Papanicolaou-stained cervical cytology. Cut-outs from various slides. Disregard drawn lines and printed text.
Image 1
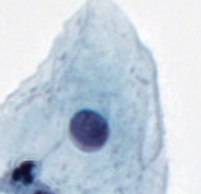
Finding: intermediate squamous cell(s)
Category: normal cellular component
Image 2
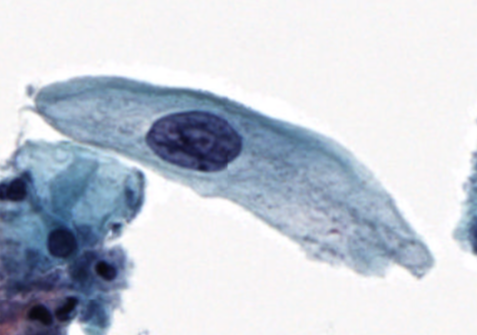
Finding: squamous metaplasia
Category: non-neoplastic finding
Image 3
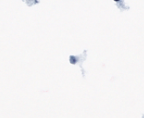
Finding: Trichomonas vaginalis
Category: organism
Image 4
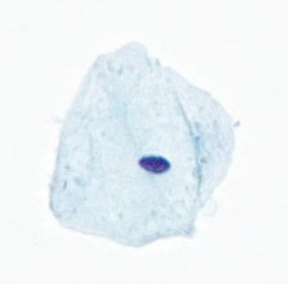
Finding: superficial squamous cell(s)
Category: normal cellular component
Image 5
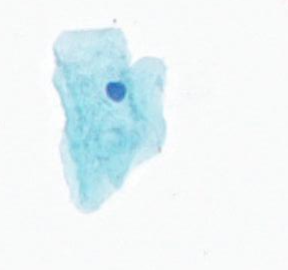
Finding: intermediate squamous cell(s)
Category: normal cellular component
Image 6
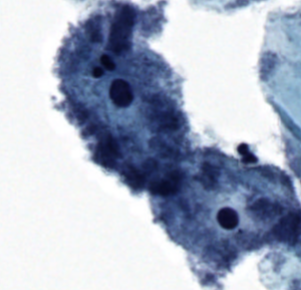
Finding: Gardnerella vaginalis (shift in flora suggestive of bacterial vaginosis)
Category: organism
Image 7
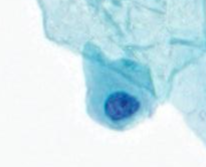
Finding: squamous metaplasia
Category: non-neoplastic finding
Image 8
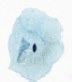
Finding: superficial squamous cell(s)
Category: normal cellular component